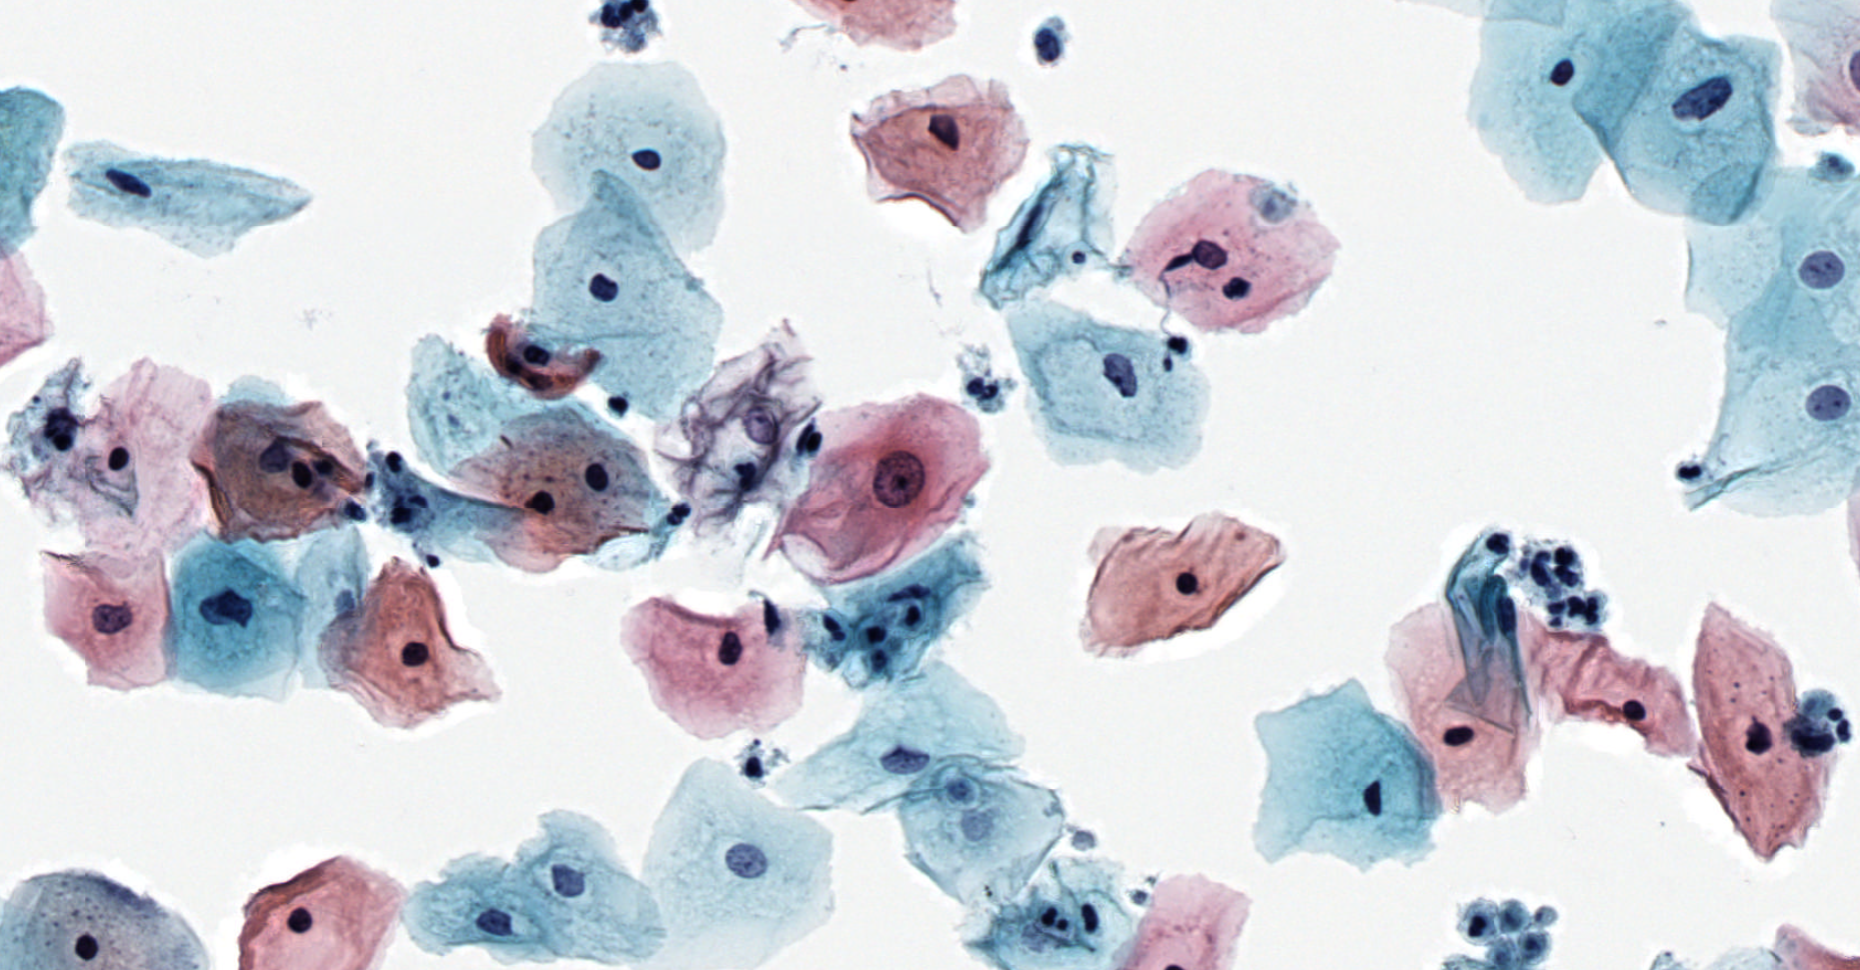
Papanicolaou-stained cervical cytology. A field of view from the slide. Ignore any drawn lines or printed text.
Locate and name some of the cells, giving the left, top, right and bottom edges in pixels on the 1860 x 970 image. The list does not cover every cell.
Superficial squamous cell(s) at left=63, top=79, right=323, bottom=330
Intermediate squamous cell(s) at left=156, top=552, right=321, bottom=706
Superficial squamous cell(s) at left=387, top=366, right=633, bottom=620
Superficial squamous cell(s) at left=511, top=36, right=762, bottom=285
Intermediate squamous cell(s) at left=595, top=742, right=862, bottom=945
Squamous cell(s) with repair at left=783, top=355, right=1020, bottom=622
Superficial squamous cell(s) at left=821, top=45, right=1066, bottom=273
Intermediate squamous cell(s) at left=909, top=728, right=1124, bottom=923
Superficial squamous cell(s) at left=1077, top=473, right=1287, bottom=690
Superficial squamous cell(s) at left=1106, top=140, right=1369, bottom=341
Superficial squamous cell(s) at left=1376, top=520, right=1624, bottom=792
Intermediate squamous cell(s) at left=1586, top=29, right=1810, bottom=253
Superficial squamous cell(s) at left=1640, top=592, right=1860, bottom=839
Intermediate squamous cell(s) at left=1665, top=298, right=1860, bottom=500